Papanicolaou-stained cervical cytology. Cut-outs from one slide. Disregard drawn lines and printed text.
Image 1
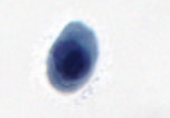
Interpretation: basal cell(s).
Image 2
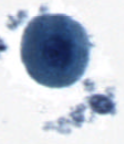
Read as parabasal cell(s).
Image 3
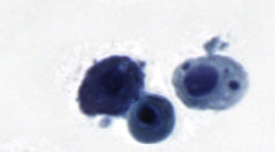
The finding here is parabasal cell(s).
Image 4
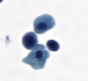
ASC-H.
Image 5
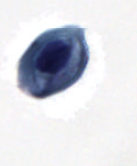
Seen here: parabasal cell(s) (category: normal cellular component).
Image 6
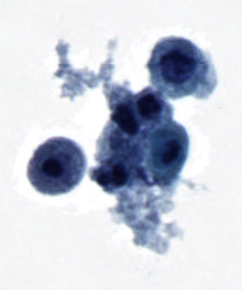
The finding here is parabasal cell(s).